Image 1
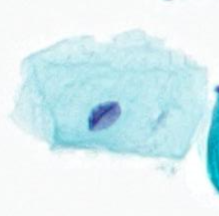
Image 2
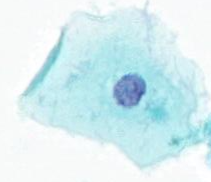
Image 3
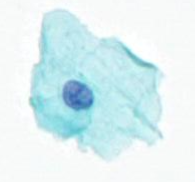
Gynecologic cytology (Pap test).
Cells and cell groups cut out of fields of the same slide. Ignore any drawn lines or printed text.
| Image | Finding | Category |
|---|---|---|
| 1 | intermediate squamous cell(s) | normal cellular component |
| 2 | intermediate squamous cell(s) | normal cellular component |
| 3 | intermediate squamous cell(s) | normal cellular component |